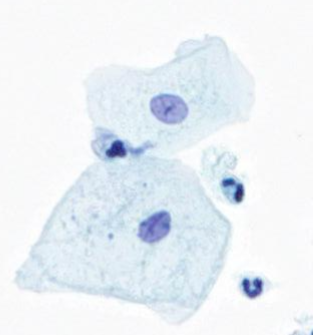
Gynecologic cytology (Pap test).
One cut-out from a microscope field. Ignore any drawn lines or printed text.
This shows intermediate squamous cell(s).